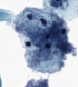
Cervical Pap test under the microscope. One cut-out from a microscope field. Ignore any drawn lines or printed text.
Finding: Gardnerella vaginalis
Category: organism